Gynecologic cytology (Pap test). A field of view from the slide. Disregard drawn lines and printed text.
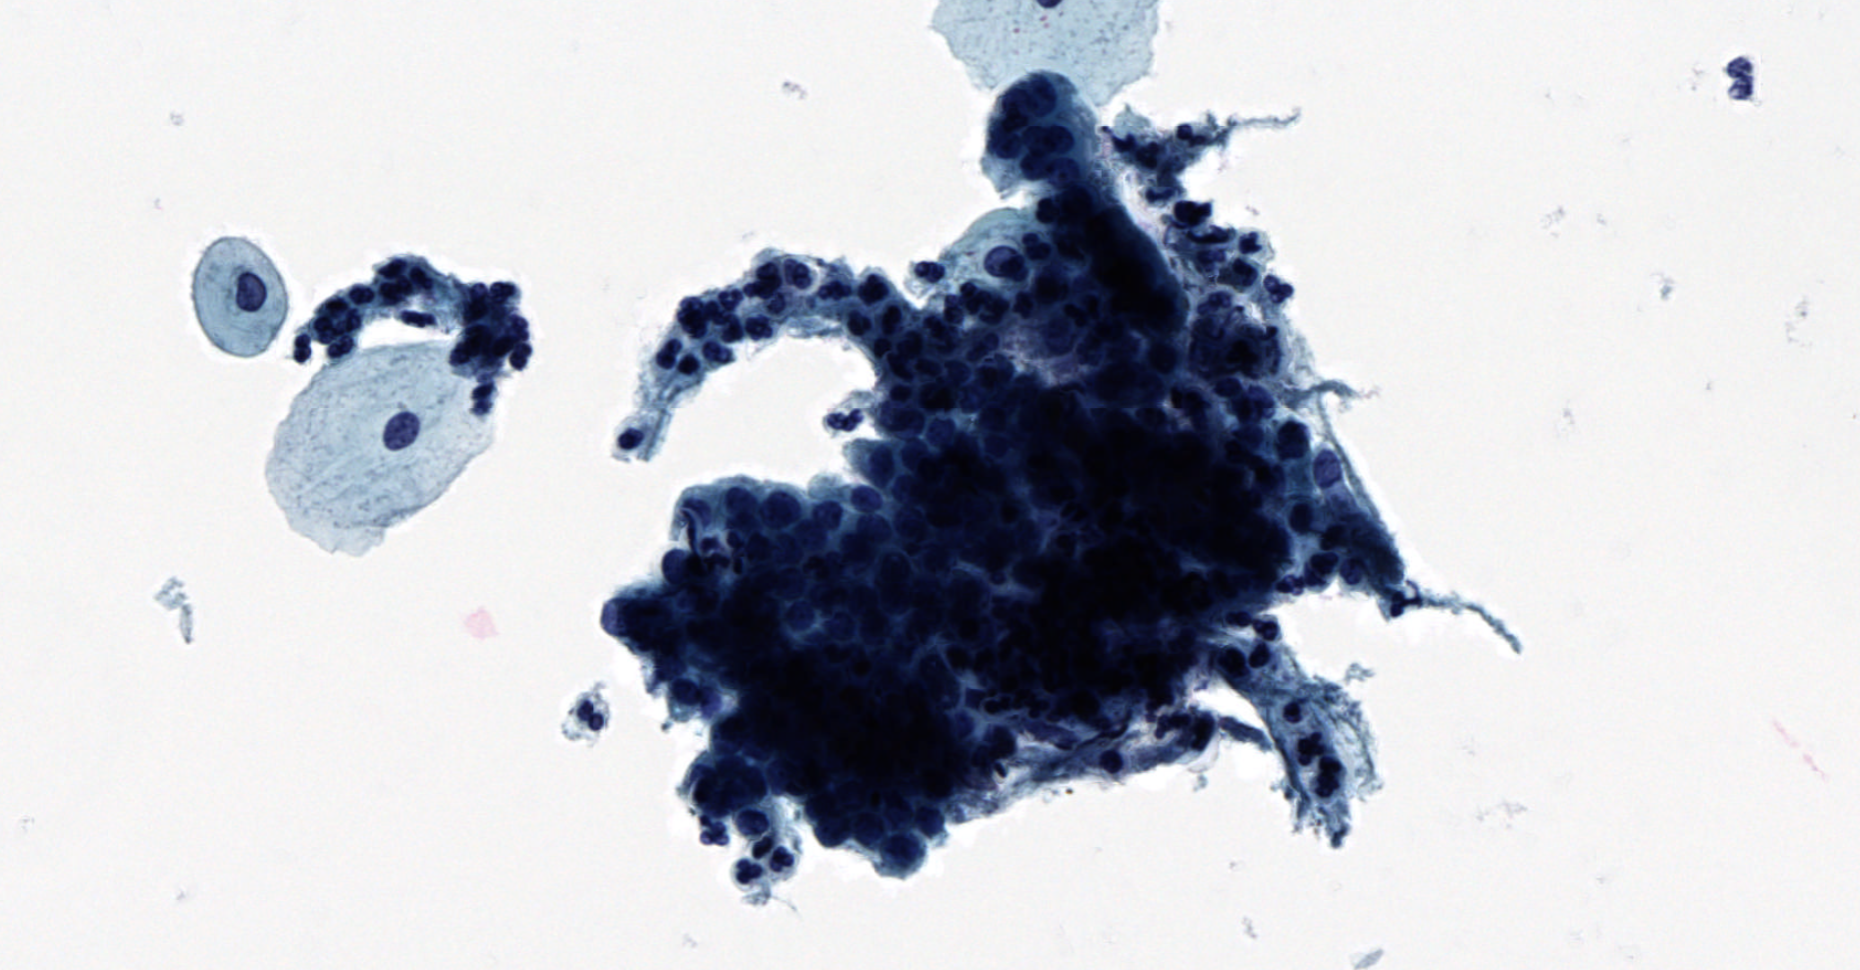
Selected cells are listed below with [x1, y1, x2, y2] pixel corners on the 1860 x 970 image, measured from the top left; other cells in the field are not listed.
- [175, 206, 553, 560]: intermediate squamous cell(s)
- [529, 672, 614, 746]: polymorphonuclear neutrophil(s)
- [613, 52, 1454, 902]: endocervical cell(s)
- [1689, 38, 1775, 136]: polymorphonuclear neutrophil(s)